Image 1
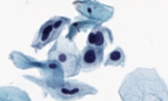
Cervical Pap test under the microscope.
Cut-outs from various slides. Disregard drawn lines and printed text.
Atypical squamous cells, cannot exclude HSIL (ASC-H). Category: epithelial cell abnormality, squamous.
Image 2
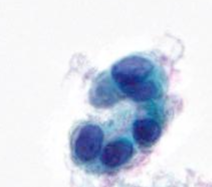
This shows high-grade squamous intraepithelial lesion (HSIL).
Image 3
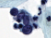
High-grade squamous intraepithelial lesion (HSIL). Category: epithelial cell abnormality, squamous.
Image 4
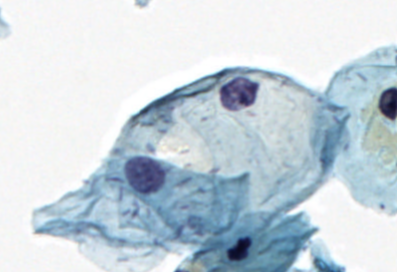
Intermediate squamous cell(s). Category: normal cellular component.
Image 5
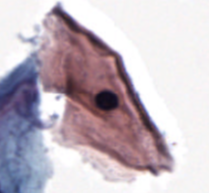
Superficial squamous cell(s). Category: normal cellular component.
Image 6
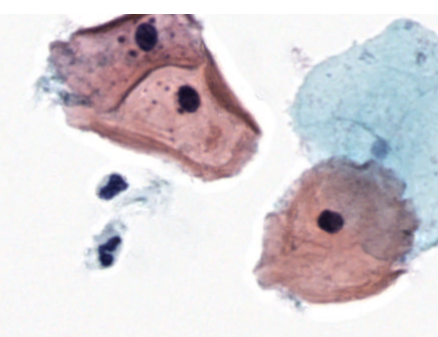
Interpretation: keratotic change.